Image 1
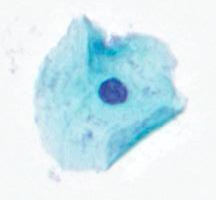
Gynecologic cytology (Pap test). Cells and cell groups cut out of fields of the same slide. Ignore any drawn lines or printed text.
{"finding": "intermediate squamous cell(s)", "category": "normal cellular component"}
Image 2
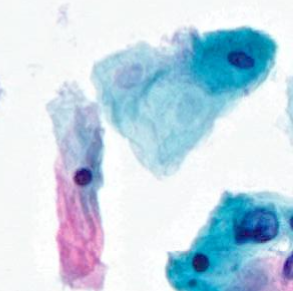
{"finding": "superficial squamous cell(s)", "category": "normal cellular component"}
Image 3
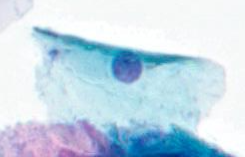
{"finding": "intermediate squamous cell(s)", "category": "normal cellular component"}
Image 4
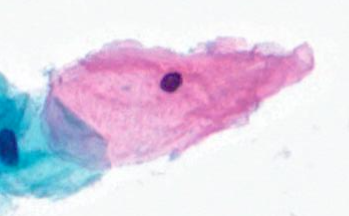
{"finding": "superficial squamous cell(s)", "category": "normal cellular component"}